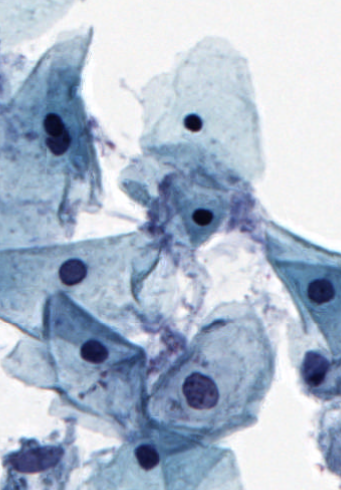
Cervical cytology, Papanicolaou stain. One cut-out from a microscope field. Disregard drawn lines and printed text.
Read as intermediate squamous cell(s).